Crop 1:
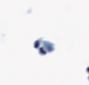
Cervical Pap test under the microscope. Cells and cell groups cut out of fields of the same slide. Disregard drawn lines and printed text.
Finding: Trichomonas vaginalis
Category: organism
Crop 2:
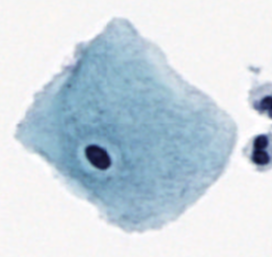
Finding: superficial squamous cell(s)
Category: normal cellular component
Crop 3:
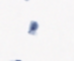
Finding: Trichomonas vaginalis
Category: organism
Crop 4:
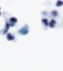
Finding: Trichomonas vaginalis
Category: organism
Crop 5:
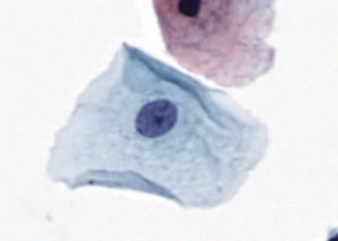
Finding: intermediate squamous cell(s)
Category: normal cellular component